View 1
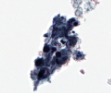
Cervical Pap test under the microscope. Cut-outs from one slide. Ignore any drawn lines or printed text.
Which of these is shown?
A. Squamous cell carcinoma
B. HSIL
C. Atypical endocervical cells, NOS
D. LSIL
B. HSIL
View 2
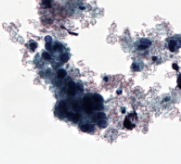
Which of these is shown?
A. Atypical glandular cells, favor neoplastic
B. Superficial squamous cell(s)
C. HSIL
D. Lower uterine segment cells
C. HSIL
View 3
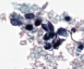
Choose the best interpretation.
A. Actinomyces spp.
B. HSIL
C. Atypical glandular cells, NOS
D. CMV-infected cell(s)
B. HSIL